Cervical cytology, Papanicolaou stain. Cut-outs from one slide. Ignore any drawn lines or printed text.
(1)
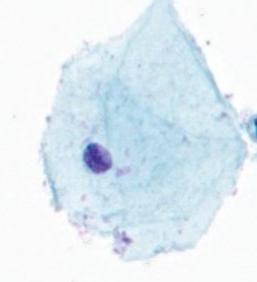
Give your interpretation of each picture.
Intermediate squamous cell(s).
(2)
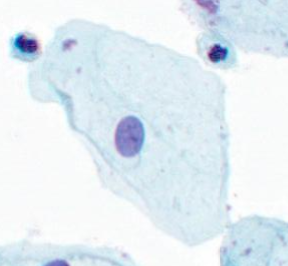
This shows intermediate squamous cell(s).
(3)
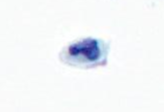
Read as neutrophil(s).
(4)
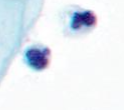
Read as neutrophil(s).
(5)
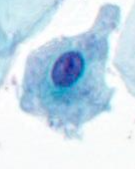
Seen here: squamous metaplasia (category: non-neoplastic finding).
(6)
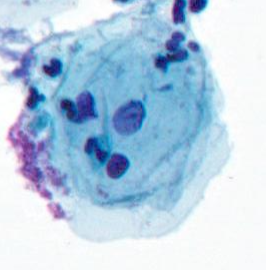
Intermediate squamous cell(s). Category: normal cellular component.